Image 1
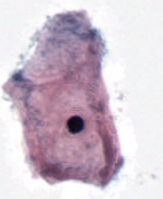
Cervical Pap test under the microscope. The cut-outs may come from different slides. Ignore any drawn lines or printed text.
Interpretation: superficial squamous cell(s).
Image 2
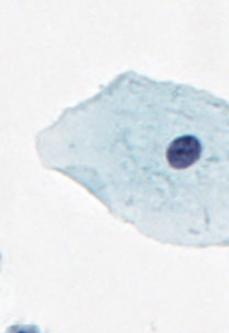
Intermediate squamous cell(s). Category: normal cellular component.
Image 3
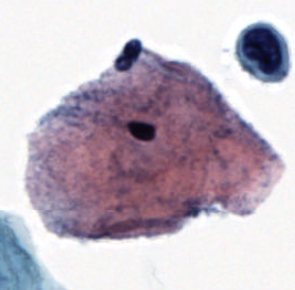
Shift in flora suggestive of bacterial vaginosis. Category: organism.